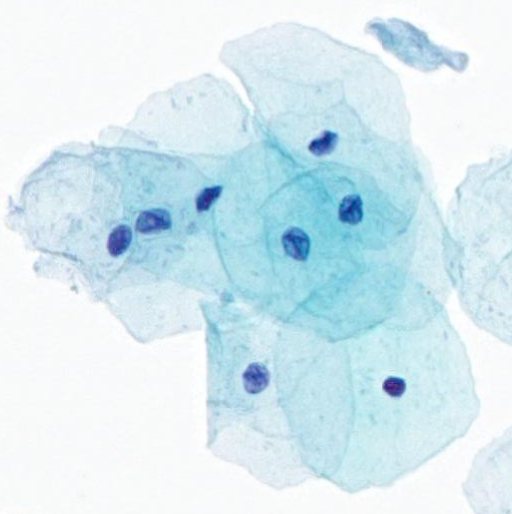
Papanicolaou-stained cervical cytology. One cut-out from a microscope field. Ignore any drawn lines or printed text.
Finding: intermediate squamous cell(s)
Category: normal cellular component